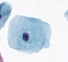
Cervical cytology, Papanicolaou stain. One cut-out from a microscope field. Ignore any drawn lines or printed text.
This shows intermediate squamous cell(s).